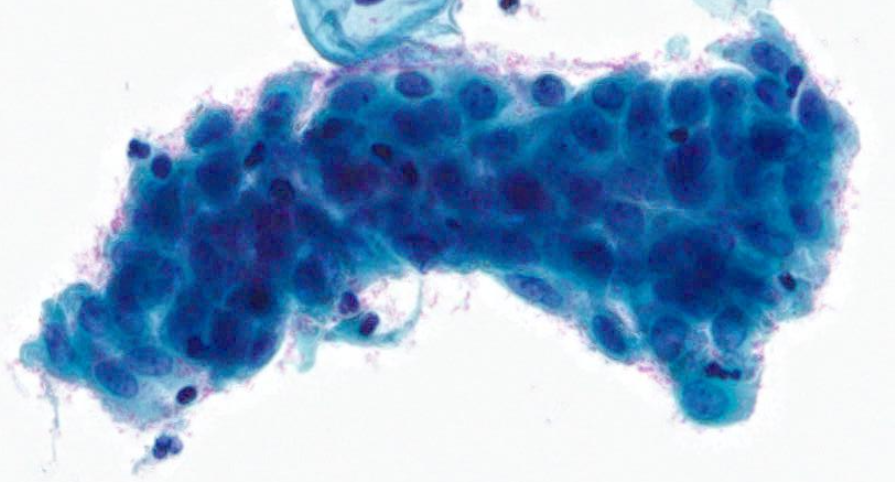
Cervical Pap test under the microscope.
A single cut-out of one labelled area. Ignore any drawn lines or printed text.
Seen here: squamous metaplasia (category: non-neoplastic finding).